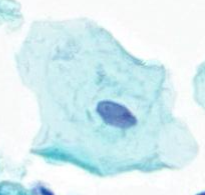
Cervical Pap test under the microscope.
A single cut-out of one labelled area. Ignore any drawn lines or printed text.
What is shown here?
This shows intermediate squamous cell(s).